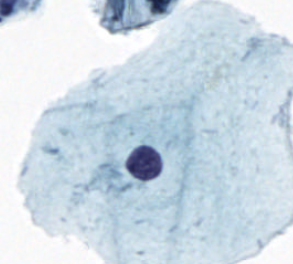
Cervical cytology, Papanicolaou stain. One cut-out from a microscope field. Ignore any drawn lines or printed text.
Seen here: intermediate squamous cell(s) (category: normal cellular component).